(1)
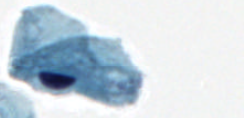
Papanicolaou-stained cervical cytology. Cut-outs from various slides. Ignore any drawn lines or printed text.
Finding: superficial squamous cell(s)
Category: normal cellular component
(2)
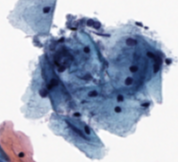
Finding: shift in flora suggestive of bacterial vaginosis
Category: organism
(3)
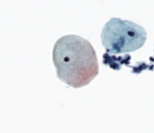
Finding: superficial squamous cell(s)
Category: normal cellular component
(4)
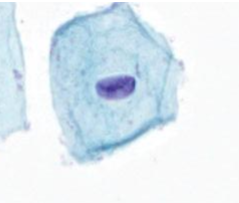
Finding: intermediate squamous cell(s)
Category: normal cellular component
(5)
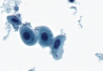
Finding: parabasal cell(s)
Category: normal cellular component
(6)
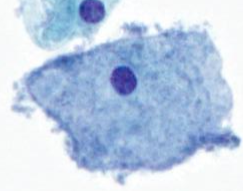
Finding: shift in flora suggestive of bacterial vaginosis
Category: organism
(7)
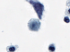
Finding: Trichomonas vaginalis
Category: organism
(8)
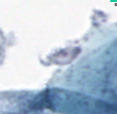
Finding: Trichomonas vaginalis
Category: organism